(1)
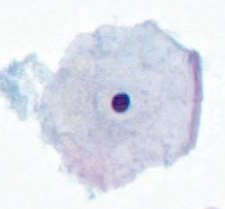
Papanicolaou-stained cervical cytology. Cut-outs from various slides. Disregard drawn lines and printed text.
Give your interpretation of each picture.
Superficial squamous cell(s).
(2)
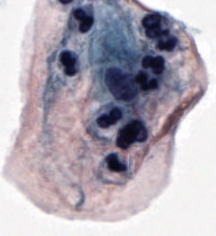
Superficial squamous cell(s).
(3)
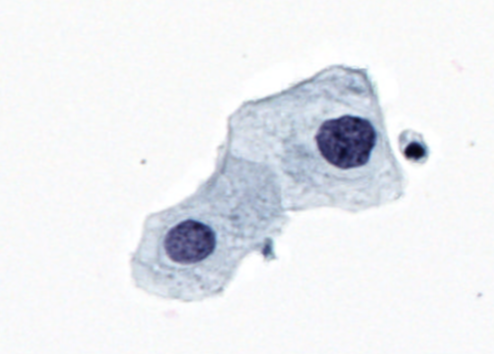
Interpretation: low-grade squamous intraepithelial lesion (LSIL).
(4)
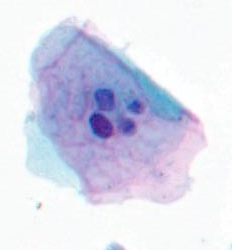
Read as superficial squamous cell(s).
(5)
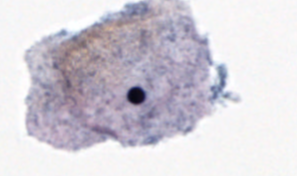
Superficial squamous cell(s).
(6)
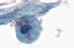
Squamous metaplasia. Category: non-neoplastic finding.
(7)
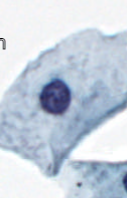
The finding here is intermediate squamous cell(s).
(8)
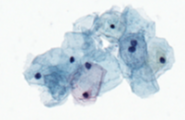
This shows Gardnerella vaginalis (shift in flora suggestive of bacterial vaginosis).